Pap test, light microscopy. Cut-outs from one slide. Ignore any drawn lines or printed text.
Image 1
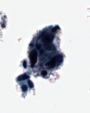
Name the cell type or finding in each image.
Read as HSIL.
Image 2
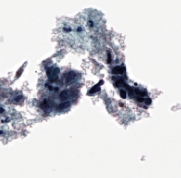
The finding here is HSIL.
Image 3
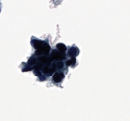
The finding here is HSIL.
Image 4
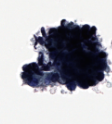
Interpretation: HSIL.
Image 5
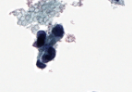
Interpretation: HSIL.